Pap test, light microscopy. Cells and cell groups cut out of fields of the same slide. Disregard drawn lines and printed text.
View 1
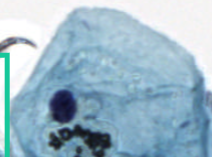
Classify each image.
Read as superficial squamous cell(s).
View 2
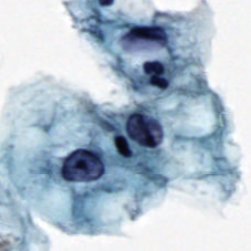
The finding here is intermediate squamous cell(s).
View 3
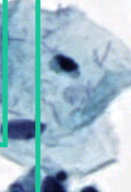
Read as intermediate squamous cell(s).
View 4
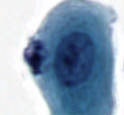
Read as parabasal cell(s).
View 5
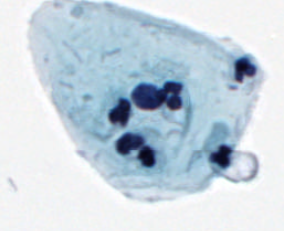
This shows intermediate squamous cell(s).